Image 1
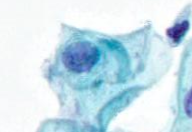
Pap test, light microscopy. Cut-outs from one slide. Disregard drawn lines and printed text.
Finding: atypical squamous cells of undetermined significance (ASC-US)
Category: epithelial cell abnormality, squamous
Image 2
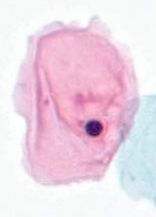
Finding: superficial squamous cell(s)
Category: normal cellular component
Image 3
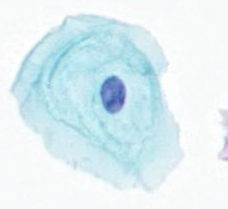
Finding: intermediate squamous cell(s)
Category: normal cellular component
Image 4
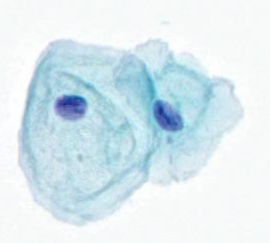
Finding: intermediate squamous cell(s)
Category: normal cellular component
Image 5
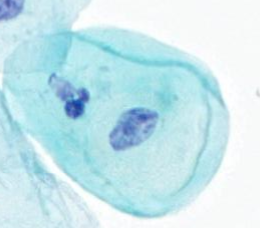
Finding: intermediate squamous cell(s)
Category: normal cellular component
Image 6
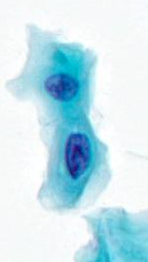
Finding: squamous metaplasia
Category: non-neoplastic finding
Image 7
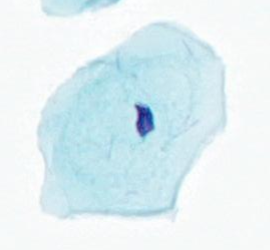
Finding: superficial squamous cell(s)
Category: normal cellular component
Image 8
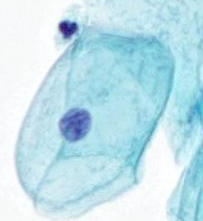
Finding: intermediate squamous cell(s)
Category: normal cellular component